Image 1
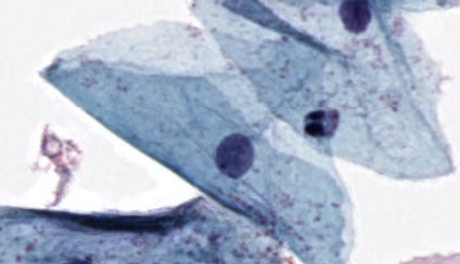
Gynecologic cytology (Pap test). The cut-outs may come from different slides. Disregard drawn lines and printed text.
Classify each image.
Intermediate squamous cell(s). Category: normal cellular component.
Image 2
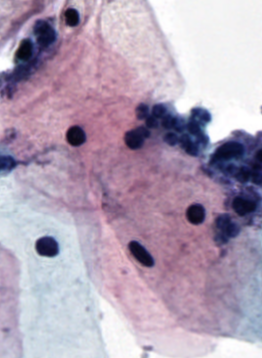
Superficial squamous cell(s). Category: normal cellular component.
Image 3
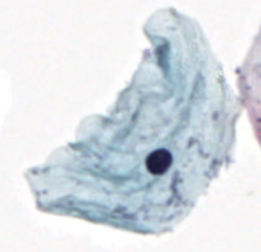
The finding here is superficial squamous cell(s).